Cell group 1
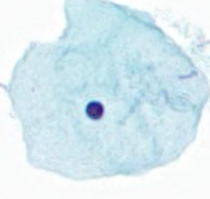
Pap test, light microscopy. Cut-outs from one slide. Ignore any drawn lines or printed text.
Seen here: superficial squamous cell(s) (category: normal cellular component).
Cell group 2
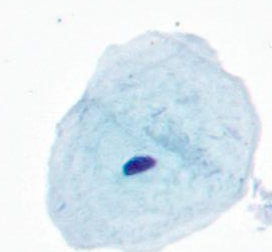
Seen here: superficial squamous cell(s) (category: normal cellular component).
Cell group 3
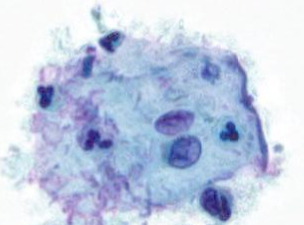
Intermediate squamous cell(s).
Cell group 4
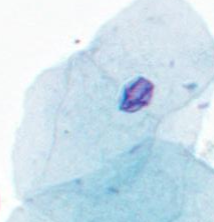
Seen here: intermediate squamous cell(s) (category: normal cellular component).
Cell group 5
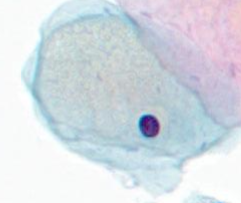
Seen here: superficial squamous cell(s) (category: normal cellular component).
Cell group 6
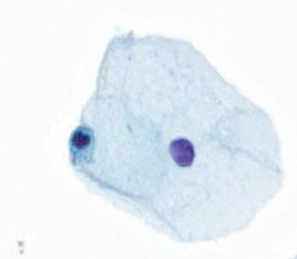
Intermediate squamous cell(s).
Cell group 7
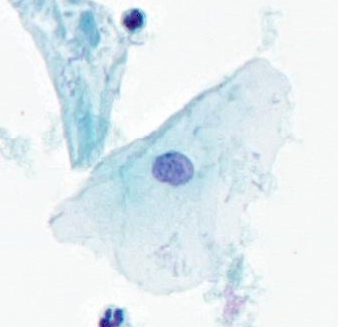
Read as intermediate squamous cell(s).
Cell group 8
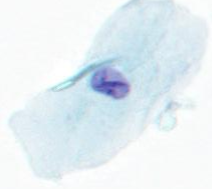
Seen here: intermediate squamous cell(s) (category: normal cellular component).